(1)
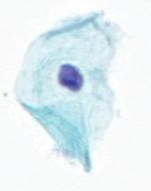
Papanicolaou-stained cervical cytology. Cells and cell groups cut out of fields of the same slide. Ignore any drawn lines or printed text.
Intermediate squamous cell(s). Category: normal cellular component.
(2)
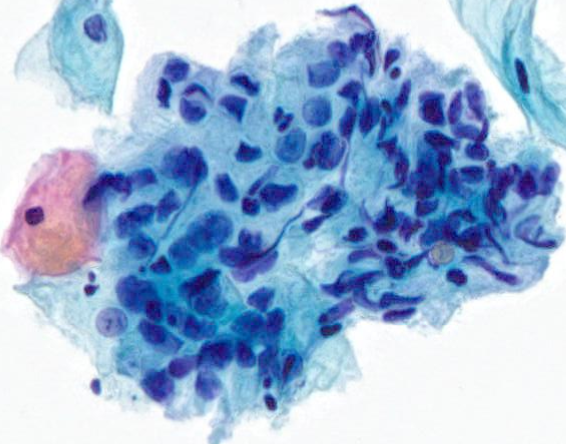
This shows squamous metaplasia.
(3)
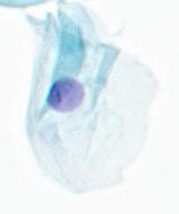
Intermediate squamous cell(s).
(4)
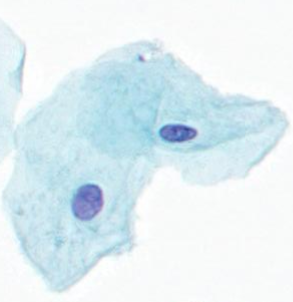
Interpretation: intermediate squamous cell(s).
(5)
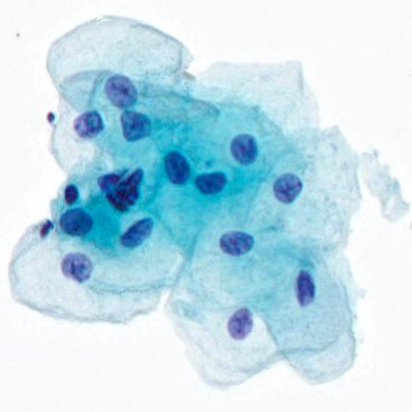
Intermediate squamous cell(s).